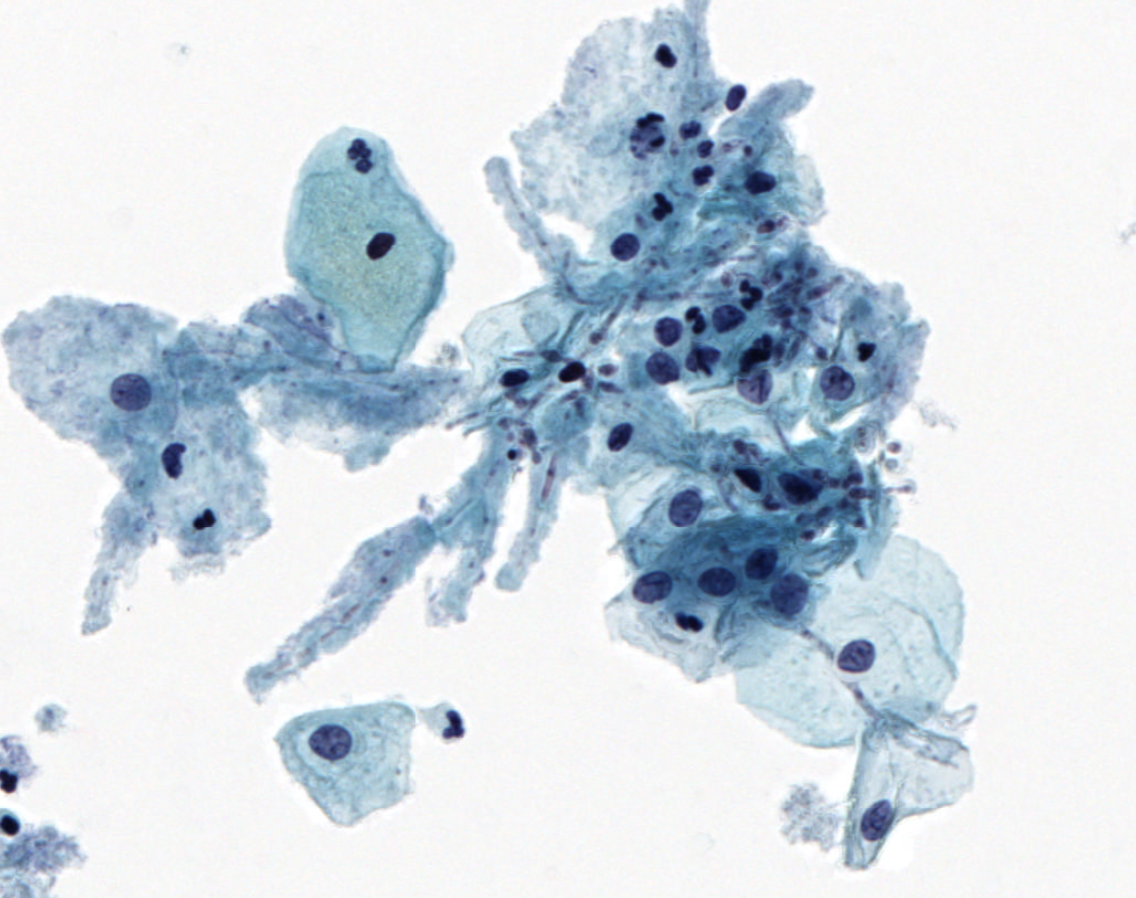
Papanicolaou-stained cervical cytology.
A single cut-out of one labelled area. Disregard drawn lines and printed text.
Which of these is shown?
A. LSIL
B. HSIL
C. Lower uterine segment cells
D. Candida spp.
D. Candida spp.